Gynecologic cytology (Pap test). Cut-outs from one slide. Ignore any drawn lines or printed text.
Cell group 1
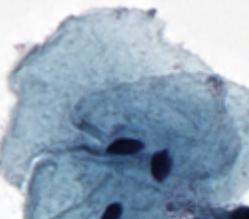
Interpretation: superficial squamous cell(s).
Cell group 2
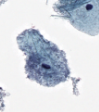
Seen here: Gardnerella vaginalis (shift in flora suggestive of bacterial vaginosis) (category: organism).
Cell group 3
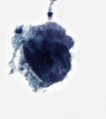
Seen here: Gardnerella vaginalis (shift in flora suggestive of bacterial vaginosis) (category: organism).
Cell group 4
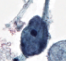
The finding here is Gardnerella vaginalis (shift in flora suggestive of bacterial vaginosis).
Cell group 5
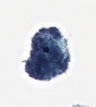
Gardnerella vaginalis (shift in flora suggestive of bacterial vaginosis). Category: organism.